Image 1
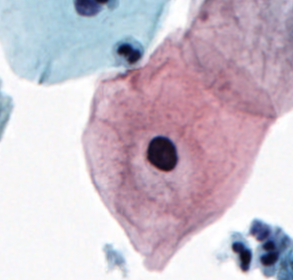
Papanicolaou-stained cervical cytology.
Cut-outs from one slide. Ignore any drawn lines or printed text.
{"finding": "superficial squamous cell(s)", "category": "normal cellular component"}
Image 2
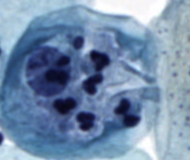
{"finding": "ASC-US", "category": "epithelial cell abnormality, squamous"}
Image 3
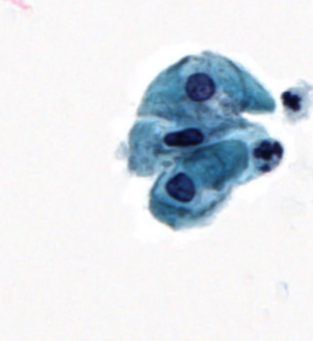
{"finding": "squamous metaplasia", "category": "non-neoplastic finding"}
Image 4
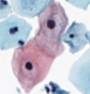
{"finding": "ASC-US", "category": "epithelial cell abnormality, squamous"}
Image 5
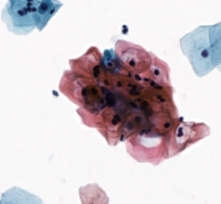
{"finding": "LSIL", "category": "epithelial cell abnormality, squamous"}